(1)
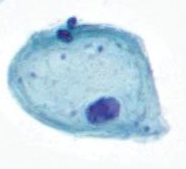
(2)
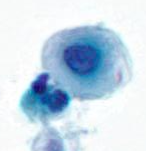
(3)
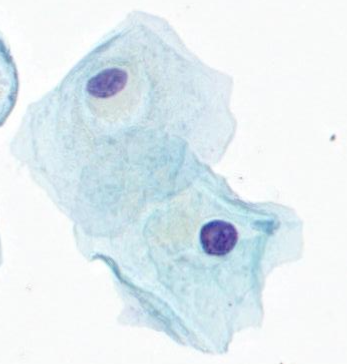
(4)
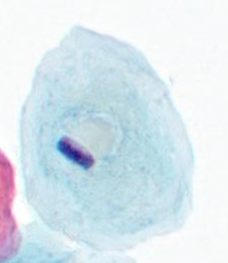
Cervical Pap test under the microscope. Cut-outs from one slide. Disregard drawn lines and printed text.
Image 1: intermediate squamous cell(s)
Image 2: parabasal cell(s)
Image 3: intermediate squamous cell(s)
Image 4: superficial squamous cell(s)